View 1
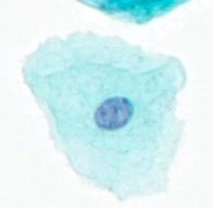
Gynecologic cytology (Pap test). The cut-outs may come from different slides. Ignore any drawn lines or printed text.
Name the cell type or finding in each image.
This shows intermediate squamous cell(s).
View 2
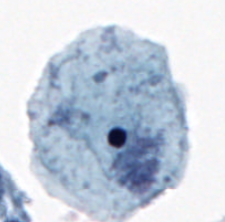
Seen here: Gardnerella vaginalis (category: organism).
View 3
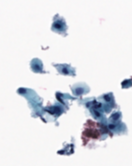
The finding here is squamous metaplasia.
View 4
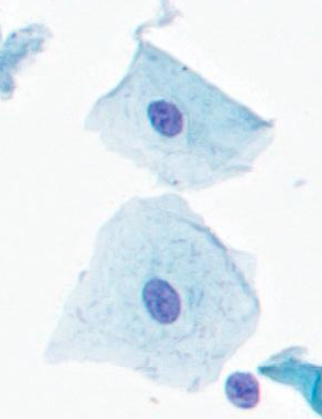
Seen here: intermediate squamous cell(s) (category: normal cellular component).